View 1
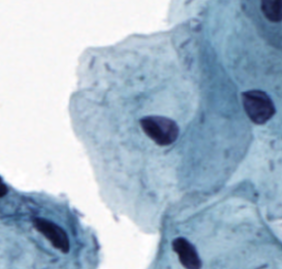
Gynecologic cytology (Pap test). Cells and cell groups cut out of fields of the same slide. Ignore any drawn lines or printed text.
Finding: intermediate squamous cell(s)
Category: normal cellular component
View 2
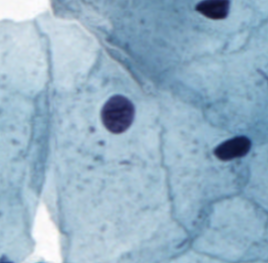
Finding: intermediate squamous cell(s)
Category: normal cellular component
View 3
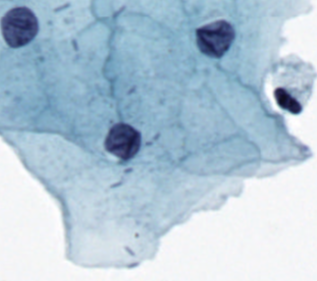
Finding: intermediate squamous cell(s)
Category: normal cellular component
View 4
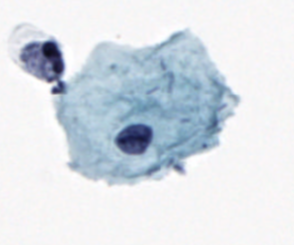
Finding: intermediate squamous cell(s)
Category: normal cellular component